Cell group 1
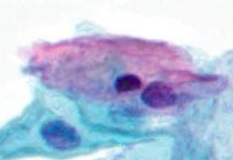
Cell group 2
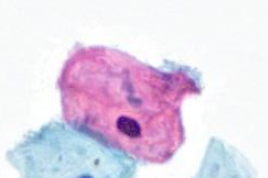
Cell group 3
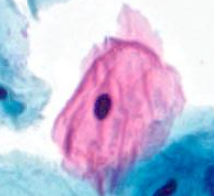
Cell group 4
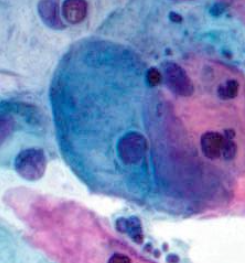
Cervical Pap test under the microscope.
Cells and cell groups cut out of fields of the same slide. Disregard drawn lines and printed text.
{"cell_group_1": "superficial squamous cell(s)", "cell_group_2": "superficial squamous cell(s)", "cell_group_3": "superficial squamous cell(s)", "cell_group_4": "Gardnerella vaginalis"}